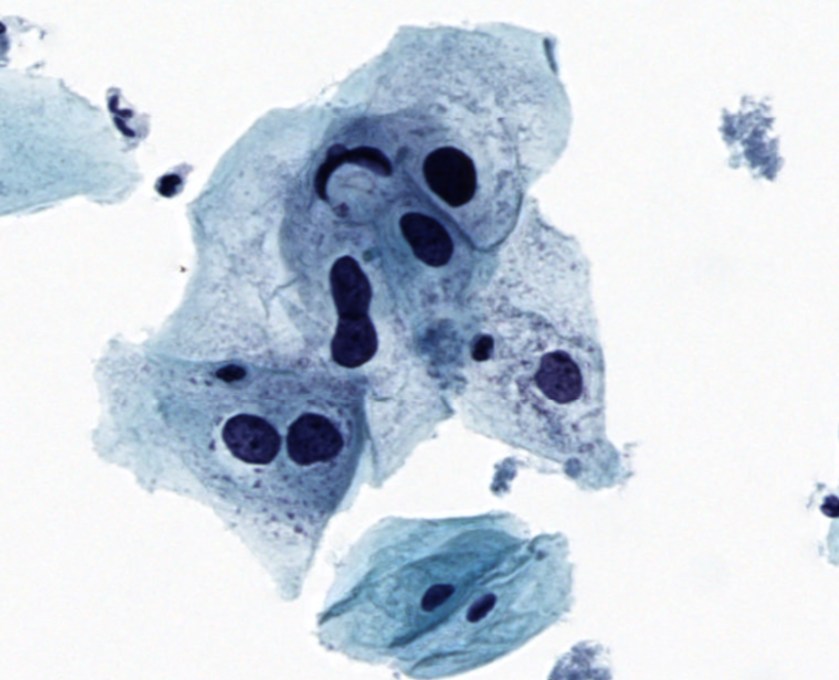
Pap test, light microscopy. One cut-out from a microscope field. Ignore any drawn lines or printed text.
The finding here is LSIL.